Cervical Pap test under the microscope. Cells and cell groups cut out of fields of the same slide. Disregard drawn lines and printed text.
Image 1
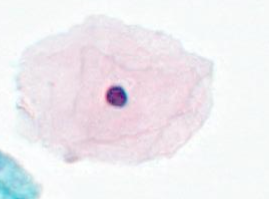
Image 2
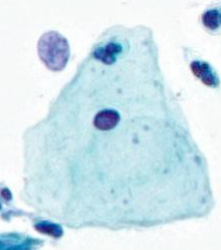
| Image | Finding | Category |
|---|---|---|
| 1 | superficial squamous cell(s) | normal cellular component |
| 2 | superficial squamous cell(s) | normal cellular component |